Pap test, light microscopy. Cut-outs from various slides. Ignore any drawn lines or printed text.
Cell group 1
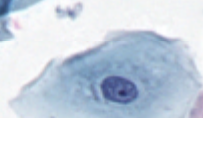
Intermediate squamous cell(s). Category: normal cellular component.
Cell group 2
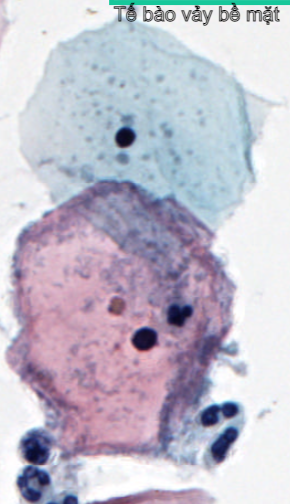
Superficial squamous cell(s). Category: normal cellular component.